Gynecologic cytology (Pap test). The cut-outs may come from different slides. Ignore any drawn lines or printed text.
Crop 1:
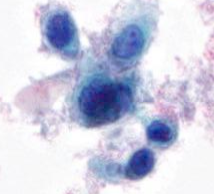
Interpretation: HSIL.
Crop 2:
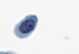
Read as HSIL.
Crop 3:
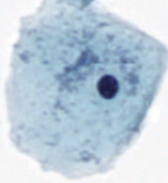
Seen here: superficial squamous cell(s) (category: normal cellular component).
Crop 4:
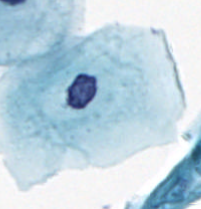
Read as intermediate squamous cell(s).
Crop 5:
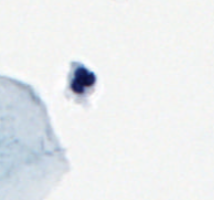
Interpretation: neutrophil(s).
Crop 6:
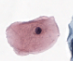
Superficial squamous cell(s).
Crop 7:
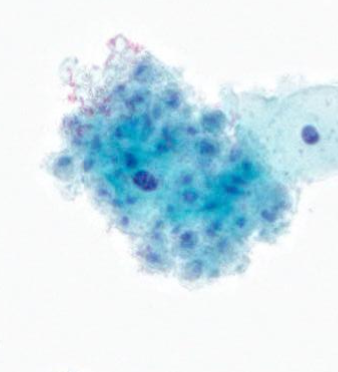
Read as Trichomonas vaginalis.
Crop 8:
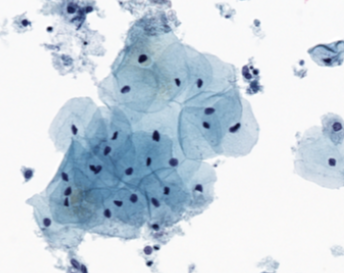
Read as superficial squamous cell(s).